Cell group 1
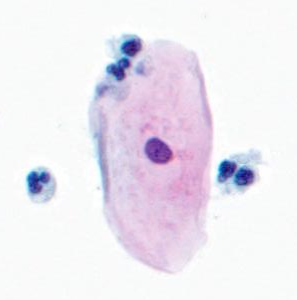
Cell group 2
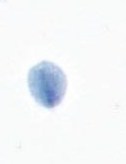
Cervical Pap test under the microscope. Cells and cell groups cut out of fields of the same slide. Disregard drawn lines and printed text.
Cell group 1: superficial squamous cell(s)
Cell group 2: Trichomonas vaginalis